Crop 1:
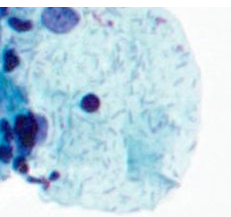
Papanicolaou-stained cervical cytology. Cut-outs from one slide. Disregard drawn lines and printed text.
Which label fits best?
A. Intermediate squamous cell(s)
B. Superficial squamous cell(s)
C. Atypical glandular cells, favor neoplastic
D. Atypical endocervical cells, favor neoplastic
B. Superficial squamous cell(s)
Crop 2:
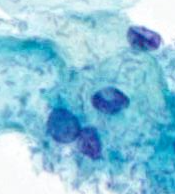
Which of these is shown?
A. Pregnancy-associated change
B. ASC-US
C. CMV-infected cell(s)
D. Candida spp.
B. ASC-US